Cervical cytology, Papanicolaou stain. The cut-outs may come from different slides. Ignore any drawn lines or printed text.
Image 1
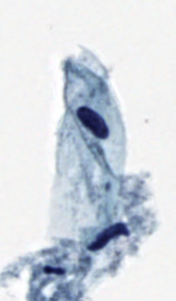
Superficial squamous cell(s).
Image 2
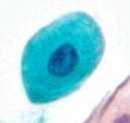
Seen here: parabasal cell(s) (category: normal cellular component).
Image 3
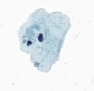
Seen here: intermediate squamous cell(s) (category: normal cellular component).
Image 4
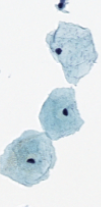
Seen here: intermediate squamous cell(s) (category: normal cellular component).
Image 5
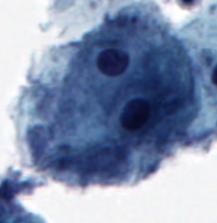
The finding here is Gardnerella vaginalis.